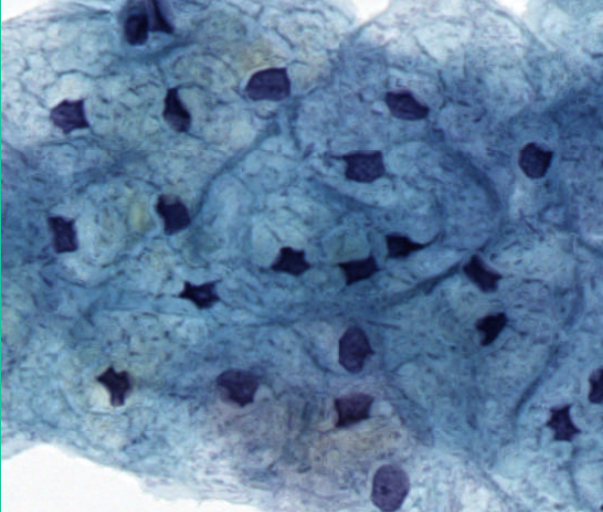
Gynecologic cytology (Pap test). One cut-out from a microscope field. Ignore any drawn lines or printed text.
{"finding": "intermediate squamous cell(s)", "category": "normal cellular component"}